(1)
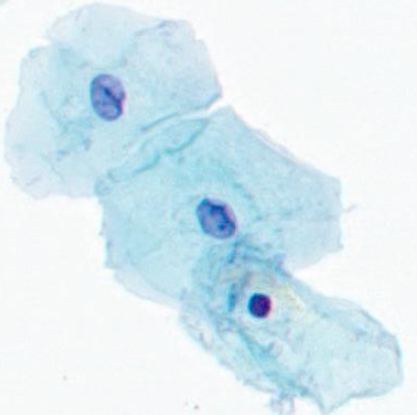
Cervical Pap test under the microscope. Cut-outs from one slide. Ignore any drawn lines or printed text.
{"finding": "intermediate squamous cell(s)", "category": "normal cellular component"}
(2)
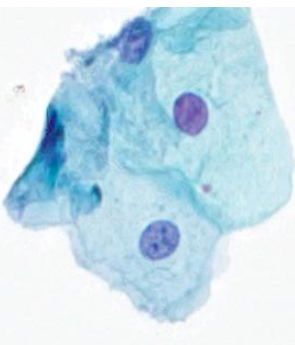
{"finding": "intermediate squamous cell(s)", "category": "normal cellular component"}
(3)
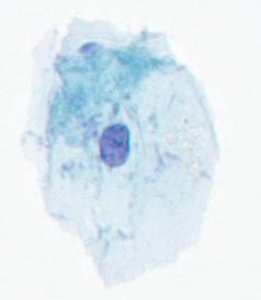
{"finding": "intermediate squamous cell(s)", "category": "normal cellular component"}
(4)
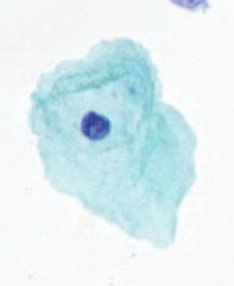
{"finding": "intermediate squamous cell(s)", "category": "normal cellular component"}
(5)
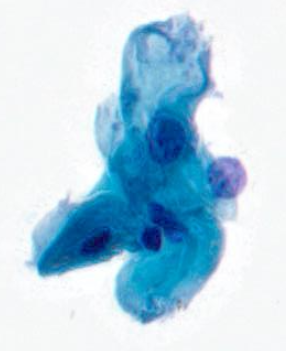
{"finding": "intermediate squamous cell(s)", "category": "normal cellular component"}
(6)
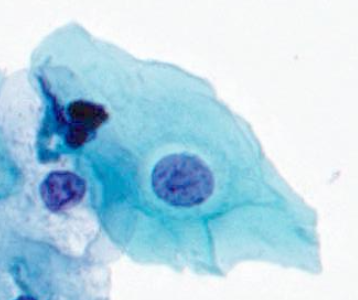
{"finding": "ASC-US", "category": "epithelial cell abnormality, squamous"}